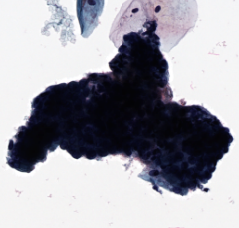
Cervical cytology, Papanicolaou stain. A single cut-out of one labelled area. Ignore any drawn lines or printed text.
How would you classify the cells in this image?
Read as endometrial cells.